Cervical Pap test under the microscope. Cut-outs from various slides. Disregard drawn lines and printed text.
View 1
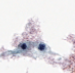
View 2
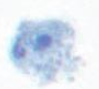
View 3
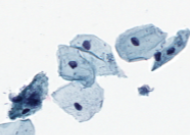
View 1: neutrophil(s)
View 2: Trichomonas vaginalis
View 3: intermediate squamous cell(s)